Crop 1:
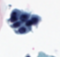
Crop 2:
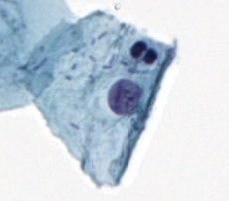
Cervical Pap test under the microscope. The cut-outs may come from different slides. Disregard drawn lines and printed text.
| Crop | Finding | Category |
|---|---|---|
| 1 | squamous metaplasia | non-neoplastic finding |
| 2 | intermediate squamous cell(s) | normal cellular component |